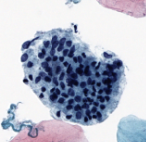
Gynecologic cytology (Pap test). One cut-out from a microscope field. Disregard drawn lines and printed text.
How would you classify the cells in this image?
Endocervical glandular cell(s).